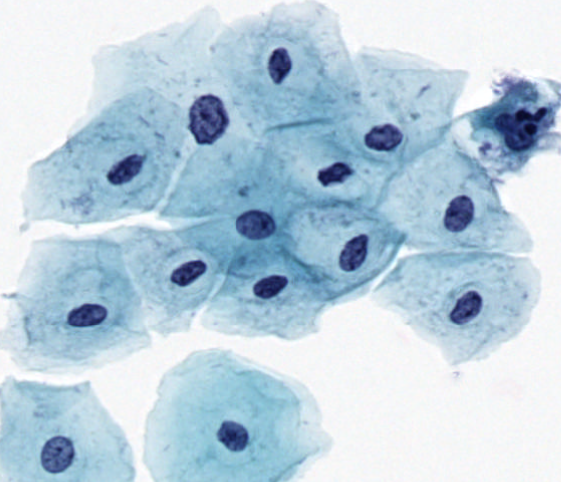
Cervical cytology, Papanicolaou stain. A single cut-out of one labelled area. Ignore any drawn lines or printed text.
The finding here is intermediate squamous cell(s).